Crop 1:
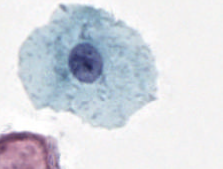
Cervical Pap test under the microscope.
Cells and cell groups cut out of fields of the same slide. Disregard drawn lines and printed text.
Interpretation: intermediate squamous cell(s).
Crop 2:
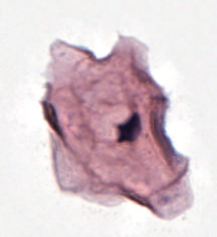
Superficial squamous cell(s). Category: normal cellular component.
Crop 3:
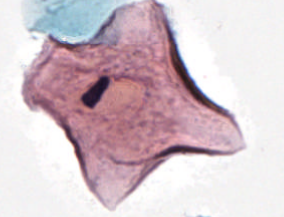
This shows superficial squamous cell(s).
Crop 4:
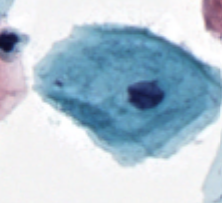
Read as intermediate squamous cell(s).
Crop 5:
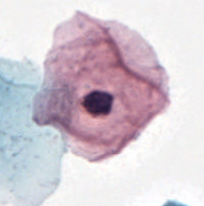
Read as superficial squamous cell(s).